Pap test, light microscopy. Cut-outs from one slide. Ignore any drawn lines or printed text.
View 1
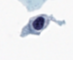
Finding: high-grade squamous intraepithelial lesion (HSIL)
Category: epithelial cell abnormality, squamous
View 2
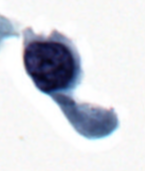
Finding: high-grade squamous intraepithelial lesion (HSIL)
Category: epithelial cell abnormality, squamous
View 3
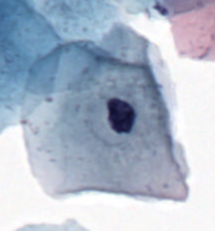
Finding: intermediate squamous cell(s)
Category: normal cellular component
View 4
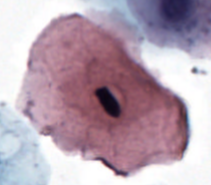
Finding: superficial squamous cell(s)
Category: normal cellular component